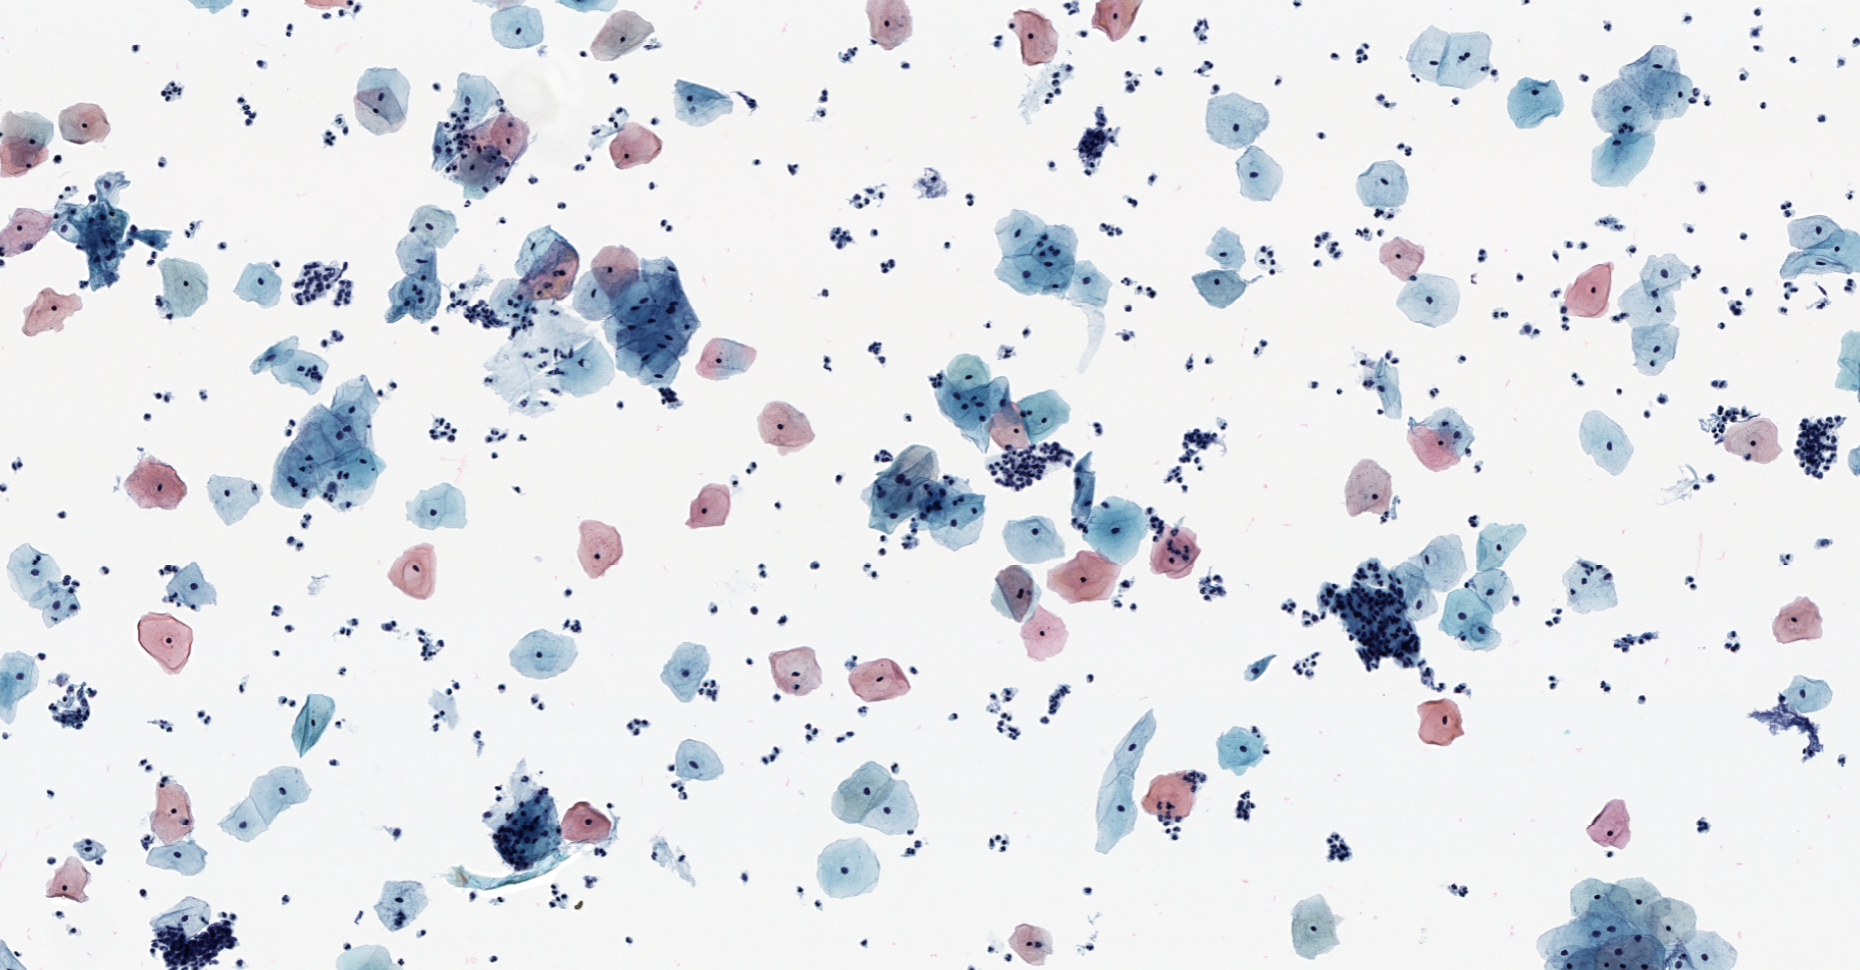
Gynecologic cytology (Pap test).
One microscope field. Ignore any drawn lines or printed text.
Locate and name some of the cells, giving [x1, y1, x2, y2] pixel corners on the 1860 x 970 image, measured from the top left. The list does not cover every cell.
- [853, 442, 945, 521]: intermediate squamous cell(s)